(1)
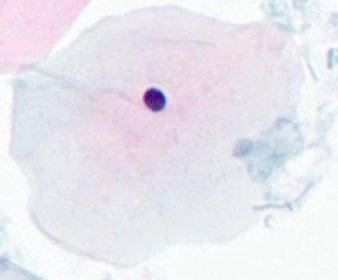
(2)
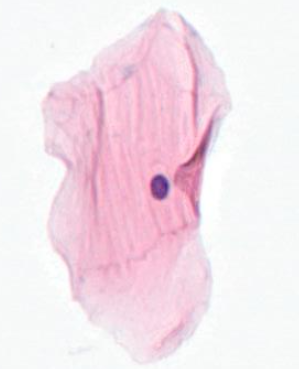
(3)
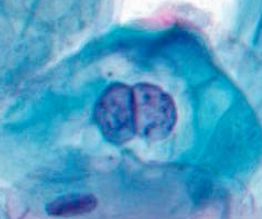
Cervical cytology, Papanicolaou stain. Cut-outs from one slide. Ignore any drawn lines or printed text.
Image 1: superficial squamous cell(s)
Image 2: superficial squamous cell(s)
Image 3: cellular changes consistent with herpes simplex virus